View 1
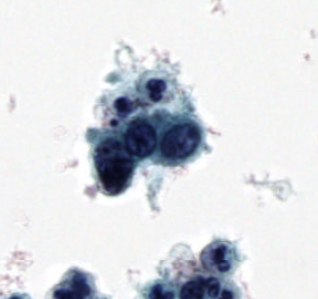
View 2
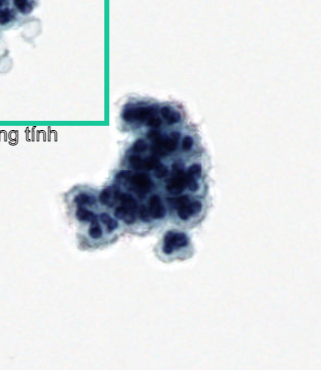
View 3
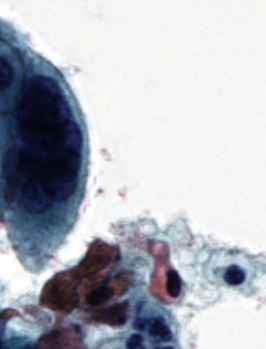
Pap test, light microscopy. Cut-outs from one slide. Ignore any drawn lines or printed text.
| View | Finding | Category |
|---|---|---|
| 1 | high-grade squamous intraepithelial lesion (HSIL) | epithelial cell abnormality, squamous |
| 2 | neutrophil(s) | - |
| 3 | squamous cell carcinoma | epithelial cell abnormality, squamous |